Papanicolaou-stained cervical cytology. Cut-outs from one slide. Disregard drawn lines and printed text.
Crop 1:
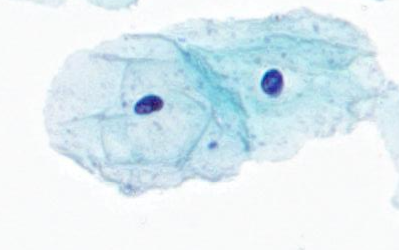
Finding: intermediate squamous cell(s)
Category: normal cellular component
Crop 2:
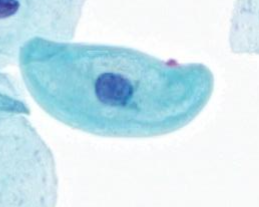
Finding: intermediate squamous cell(s)
Category: normal cellular component
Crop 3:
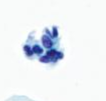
Finding: neutrophil(s)